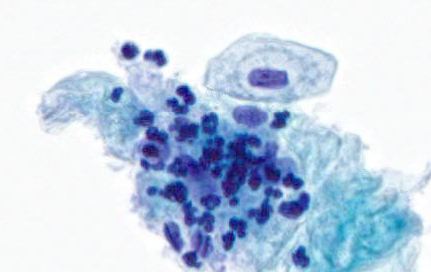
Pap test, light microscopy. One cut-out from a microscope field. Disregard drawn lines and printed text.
{"finding": "neutrophil(s)"}